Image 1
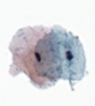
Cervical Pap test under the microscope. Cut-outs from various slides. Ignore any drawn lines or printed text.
Seen here: superficial squamous cell(s) (category: normal cellular component).
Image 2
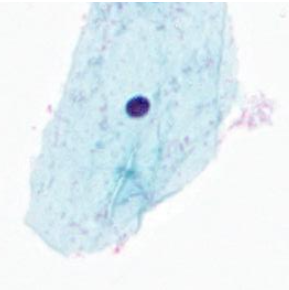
Read as superficial squamous cell(s).
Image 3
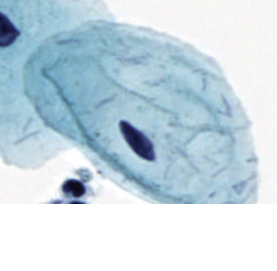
Interpretation: superficial squamous cell(s).
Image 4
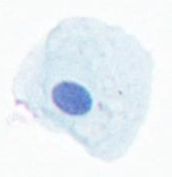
Interpretation: intermediate squamous cell(s).
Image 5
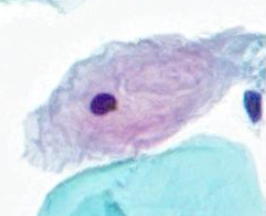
The finding here is superficial squamous cell(s).
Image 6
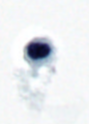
Interpretation: lymphocyte(s).